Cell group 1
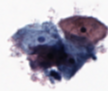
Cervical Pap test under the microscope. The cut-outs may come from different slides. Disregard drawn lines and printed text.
Gardnerella vaginalis (shift in flora suggestive of bacterial vaginosis).
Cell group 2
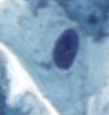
Intermediate squamous cell(s).
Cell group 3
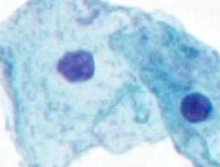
This shows Gardnerella vaginalis (shift in flora suggestive of bacterial vaginosis).
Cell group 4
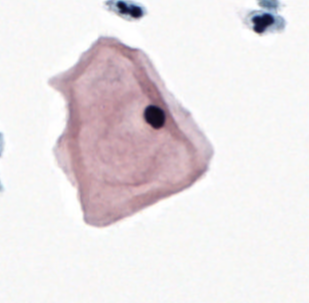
Read as superficial squamous cell(s).
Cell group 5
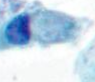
Seen here: endocervical glandular cell(s) (category: normal cellular component).
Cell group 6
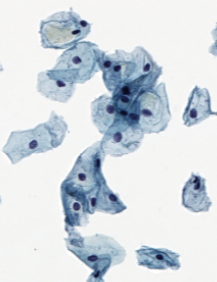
The finding here is intermediate squamous cell(s).
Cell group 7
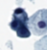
Seen here: parabasal cell(s) (category: normal cellular component).
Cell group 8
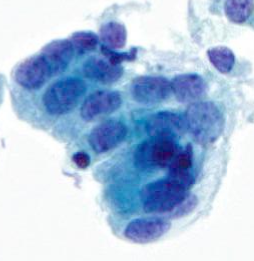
The finding here is endocervical glandular cell(s).